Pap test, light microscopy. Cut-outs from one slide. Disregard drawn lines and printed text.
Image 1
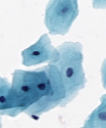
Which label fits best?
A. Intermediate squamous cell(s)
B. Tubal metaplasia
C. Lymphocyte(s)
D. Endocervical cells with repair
A. Intermediate squamous cell(s)
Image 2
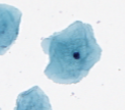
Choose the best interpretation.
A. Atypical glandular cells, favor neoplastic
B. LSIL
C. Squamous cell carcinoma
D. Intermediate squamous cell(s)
D. Intermediate squamous cell(s)